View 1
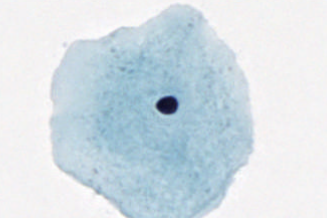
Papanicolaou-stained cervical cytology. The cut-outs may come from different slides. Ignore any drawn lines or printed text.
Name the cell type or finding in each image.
Seen here: superficial squamous cell(s) (category: normal cellular component).
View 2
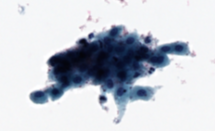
Parabasal cell(s). Category: normal cellular component.